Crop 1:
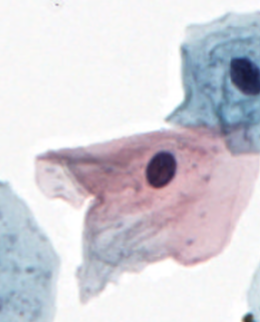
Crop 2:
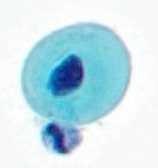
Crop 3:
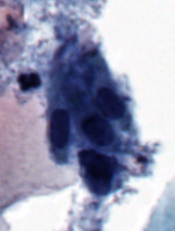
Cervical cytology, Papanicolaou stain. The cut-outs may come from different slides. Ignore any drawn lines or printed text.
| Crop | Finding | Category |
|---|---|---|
| 1 | superficial squamous cell(s) | normal cellular component |
| 2 | ASC-US | epithelial cell abnormality, squamous |
| 3 | endocervical glandular cell(s) | normal cellular component |